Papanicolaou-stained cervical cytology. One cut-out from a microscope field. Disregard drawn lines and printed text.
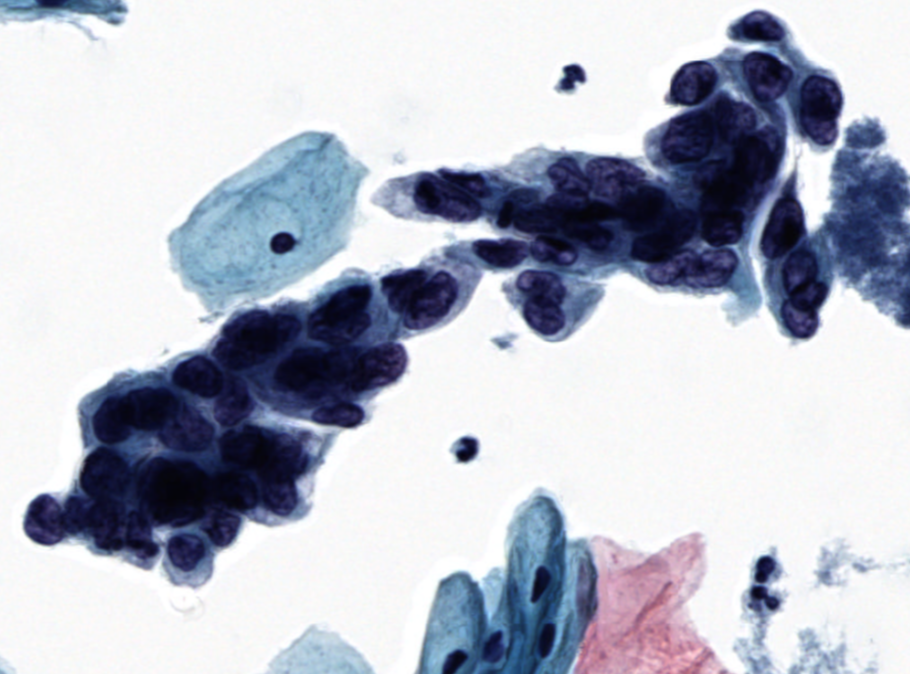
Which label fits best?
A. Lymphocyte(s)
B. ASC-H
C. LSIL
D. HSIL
D. HSIL